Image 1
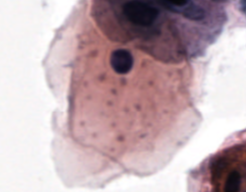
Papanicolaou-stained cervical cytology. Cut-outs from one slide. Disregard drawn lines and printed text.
Superficial squamous cell(s). Category: normal cellular component.
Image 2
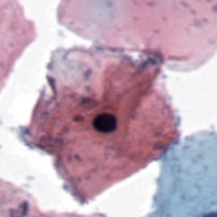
The finding here is superficial squamous cell(s).